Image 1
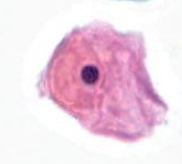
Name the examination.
Cervical cytology, Papanicolaou stain.
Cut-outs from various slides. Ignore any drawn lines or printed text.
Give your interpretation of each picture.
Superficial squamous cell(s).
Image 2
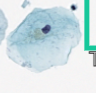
Interpretation: intermediate squamous cell(s).
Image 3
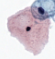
Seen here: superficial squamous cell(s) (category: normal cellular component).
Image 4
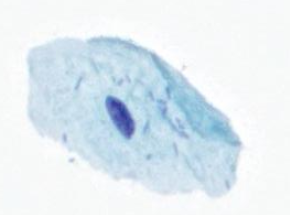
Intermediate squamous cell(s). Category: normal cellular component.
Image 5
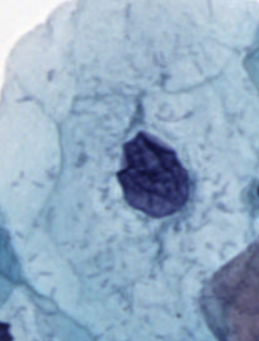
Interpretation: ASC-US.